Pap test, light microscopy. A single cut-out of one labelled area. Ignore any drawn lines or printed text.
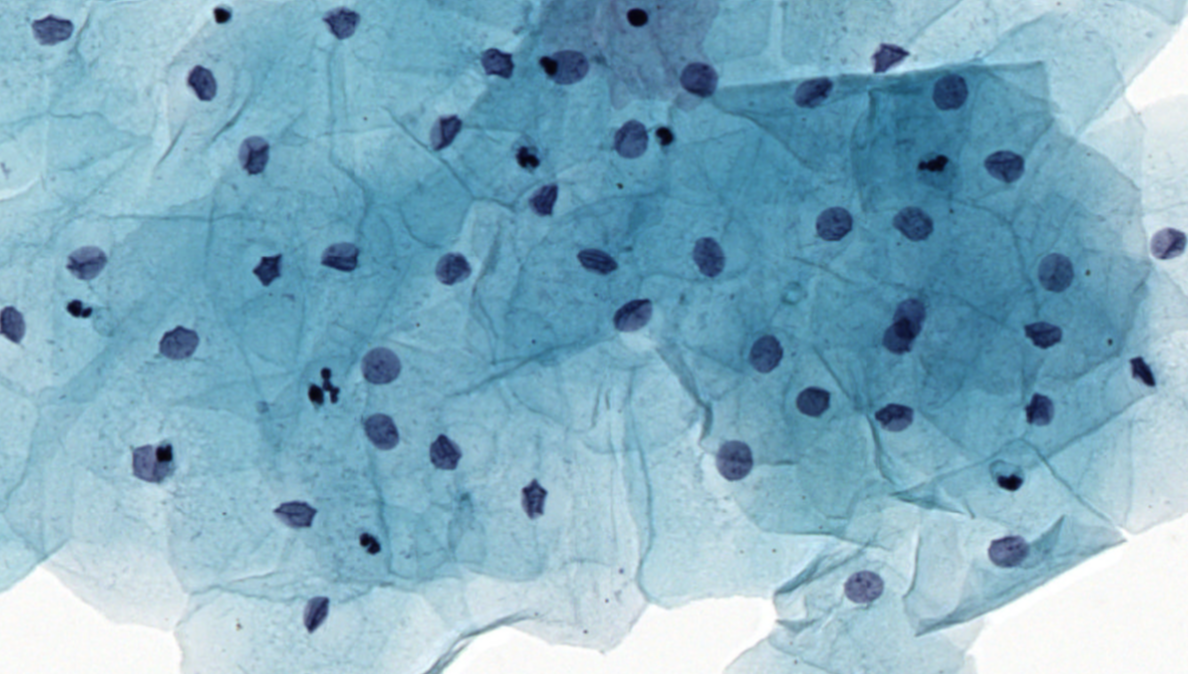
The finding here is superficial squamous cell(s).